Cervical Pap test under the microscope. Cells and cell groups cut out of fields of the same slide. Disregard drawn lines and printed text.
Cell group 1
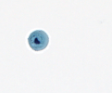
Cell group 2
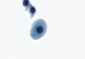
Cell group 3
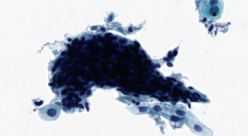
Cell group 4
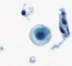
Cell group 1: parabasal cell(s)
Cell group 2: parabasal cell(s)
Cell group 3: parabasal cell(s)
Cell group 4: parabasal cell(s)